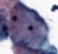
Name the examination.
Cervical Pap test under the microscope.
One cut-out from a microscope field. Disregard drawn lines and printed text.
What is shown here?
Interpretation: Gardnerella vaginalis (shift in flora suggestive of bacterial vaginosis).